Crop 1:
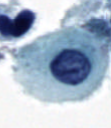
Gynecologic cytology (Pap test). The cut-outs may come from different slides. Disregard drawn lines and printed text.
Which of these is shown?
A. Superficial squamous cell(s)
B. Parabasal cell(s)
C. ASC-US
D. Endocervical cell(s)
B. Parabasal cell(s)
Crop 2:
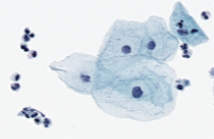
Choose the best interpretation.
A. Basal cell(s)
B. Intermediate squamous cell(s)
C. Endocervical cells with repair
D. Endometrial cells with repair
B. Intermediate squamous cell(s)
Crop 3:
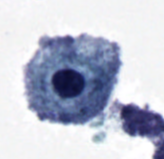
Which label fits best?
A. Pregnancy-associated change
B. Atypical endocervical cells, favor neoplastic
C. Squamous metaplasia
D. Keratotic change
C. Squamous metaplasia